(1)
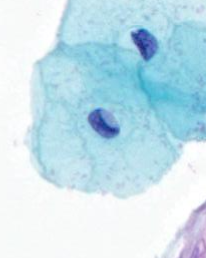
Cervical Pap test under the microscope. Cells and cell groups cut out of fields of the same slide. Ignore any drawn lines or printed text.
Seen here: intermediate squamous cell(s) (category: normal cellular component).
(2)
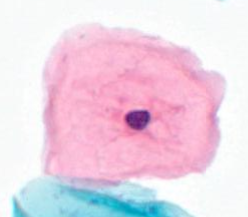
Read as superficial squamous cell(s).
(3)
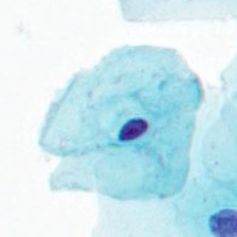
Superficial squamous cell(s).